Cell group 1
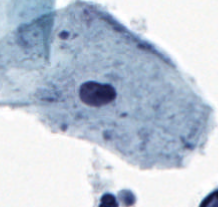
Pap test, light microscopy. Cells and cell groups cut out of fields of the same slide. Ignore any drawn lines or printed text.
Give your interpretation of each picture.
This shows intermediate squamous cell(s).
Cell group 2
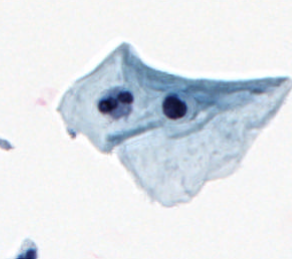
Seen here: superficial squamous cell(s) (category: normal cellular component).
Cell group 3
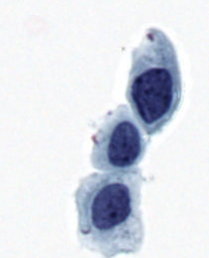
Low-grade squamous intraepithelial lesion (LSIL).
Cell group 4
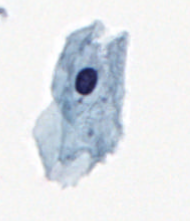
The finding here is superficial squamous cell(s).
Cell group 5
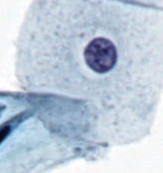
This shows intermediate squamous cell(s).
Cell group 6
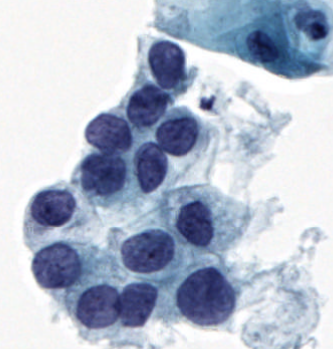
Interpretation: HSIL.